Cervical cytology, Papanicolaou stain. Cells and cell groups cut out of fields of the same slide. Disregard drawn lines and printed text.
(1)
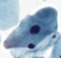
Interpretation: ASC-US.
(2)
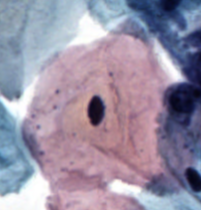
Superficial squamous cell(s). Category: normal cellular component.
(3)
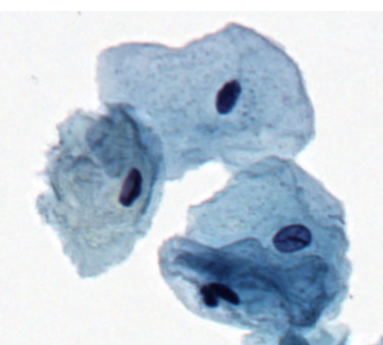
Intermediate squamous cell(s). Category: normal cellular component.